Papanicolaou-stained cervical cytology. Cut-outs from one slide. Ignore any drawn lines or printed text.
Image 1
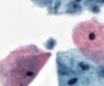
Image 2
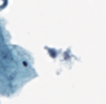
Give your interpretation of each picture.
Image 1: Trichomonas vaginalis
Image 2: Trichomonas vaginalis